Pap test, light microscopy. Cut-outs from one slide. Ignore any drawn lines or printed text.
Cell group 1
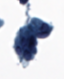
Endocervical cell(s).
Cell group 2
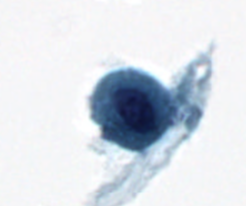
Seen here: squamous metaplasia (category: non-neoplastic finding).
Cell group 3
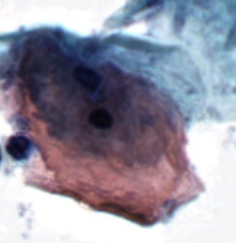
Interpretation: superficial squamous cell(s).
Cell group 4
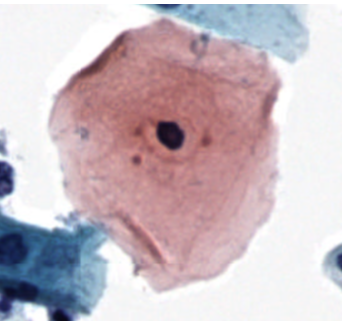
Superficial squamous cell(s). Category: normal cellular component.
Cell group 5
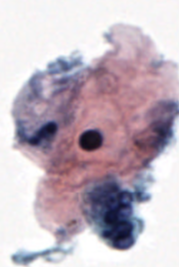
This shows superficial squamous cell(s).
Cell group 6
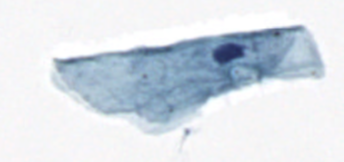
Intermediate squamous cell(s).
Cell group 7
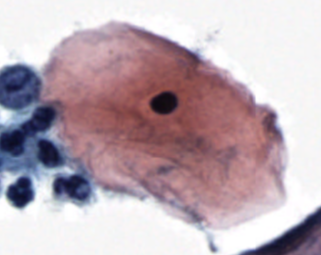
Superficial squamous cell(s). Category: normal cellular component.
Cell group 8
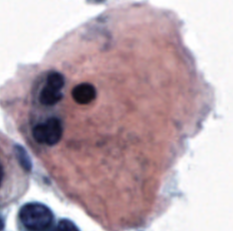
Superficial squamous cell(s).